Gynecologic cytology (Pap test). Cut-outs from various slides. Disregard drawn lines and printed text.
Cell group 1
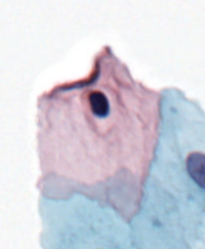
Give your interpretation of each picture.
Superficial squamous cell(s).
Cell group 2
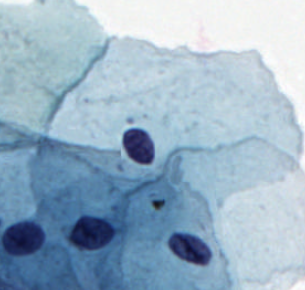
Seen here: intermediate squamous cell(s) (category: normal cellular component).
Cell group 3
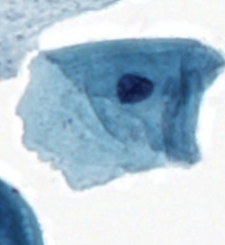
Intermediate squamous cell(s). Category: normal cellular component.
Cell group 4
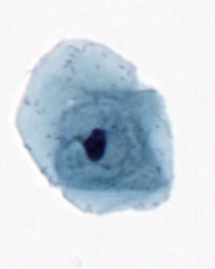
Seen here: superficial squamous cell(s) (category: normal cellular component).
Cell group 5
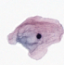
Superficial squamous cell(s). Category: normal cellular component.
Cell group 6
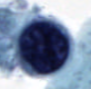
ASC-H. Category: epithelial cell abnormality, squamous.